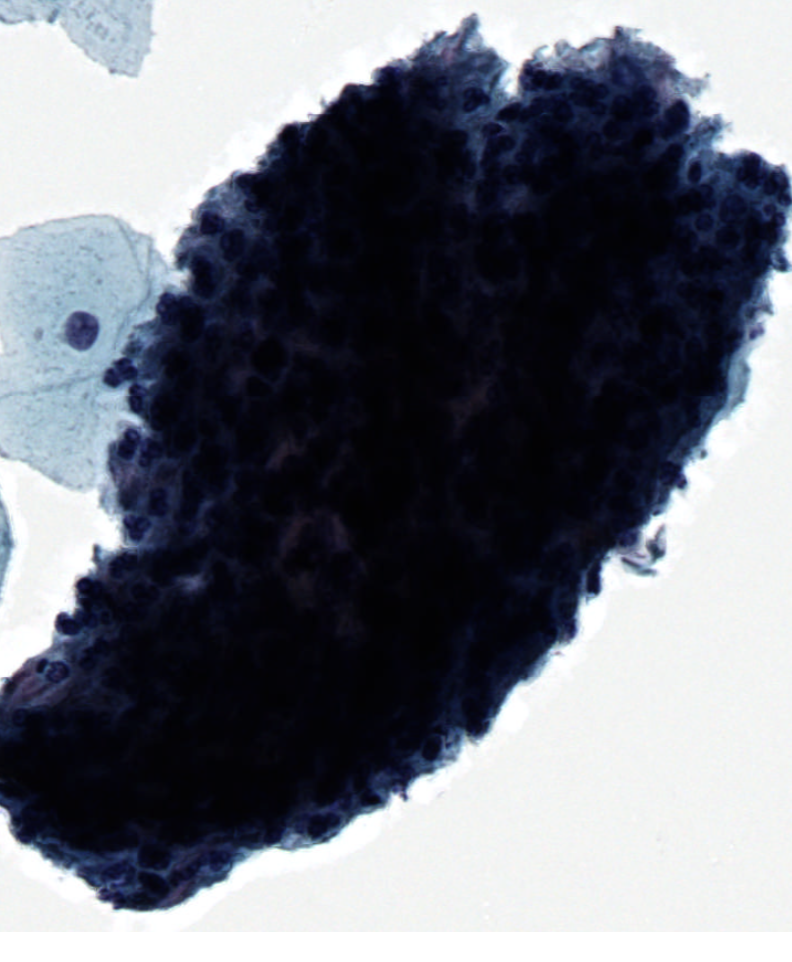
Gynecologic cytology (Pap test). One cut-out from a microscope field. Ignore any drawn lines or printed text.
The finding here is endometrial cells.